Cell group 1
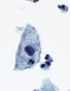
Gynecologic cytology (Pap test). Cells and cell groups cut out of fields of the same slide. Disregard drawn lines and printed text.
This shows intermediate squamous cell(s).
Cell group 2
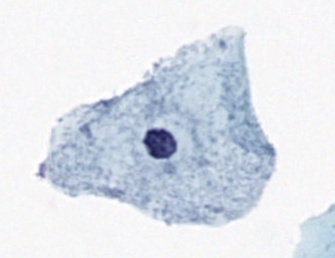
Interpretation: intermediate squamous cell(s).
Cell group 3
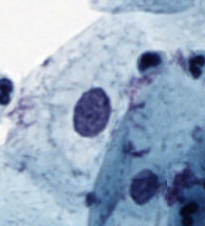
Seen here: intermediate squamous cell(s) (category: normal cellular component).
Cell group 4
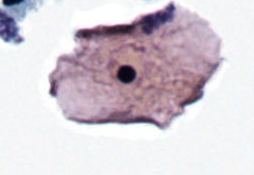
Superficial squamous cell(s).
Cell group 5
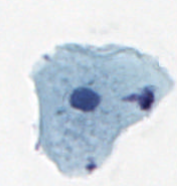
Seen here: intermediate squamous cell(s) (category: normal cellular component).
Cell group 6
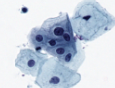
Read as parabasal cell(s).